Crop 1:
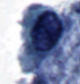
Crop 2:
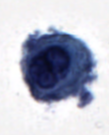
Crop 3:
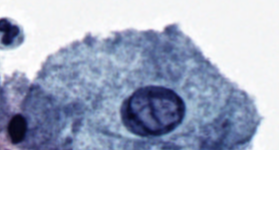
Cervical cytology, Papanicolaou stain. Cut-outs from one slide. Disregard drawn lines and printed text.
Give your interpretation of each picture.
Crop 1: ASC-H
Crop 2: ASC-H
Crop 3: low-grade squamous intraepithelial lesion (LSIL)